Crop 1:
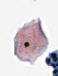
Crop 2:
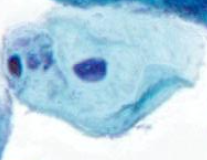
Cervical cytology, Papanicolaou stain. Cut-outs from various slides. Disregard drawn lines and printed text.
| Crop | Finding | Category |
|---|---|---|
| 1 | superficial squamous cell(s) | normal cellular component |
| 2 | superficial squamous cell(s) | normal cellular component |